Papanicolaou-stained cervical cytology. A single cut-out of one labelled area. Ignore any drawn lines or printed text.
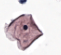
Superficial squamous cell(s). Category: normal cellular component.